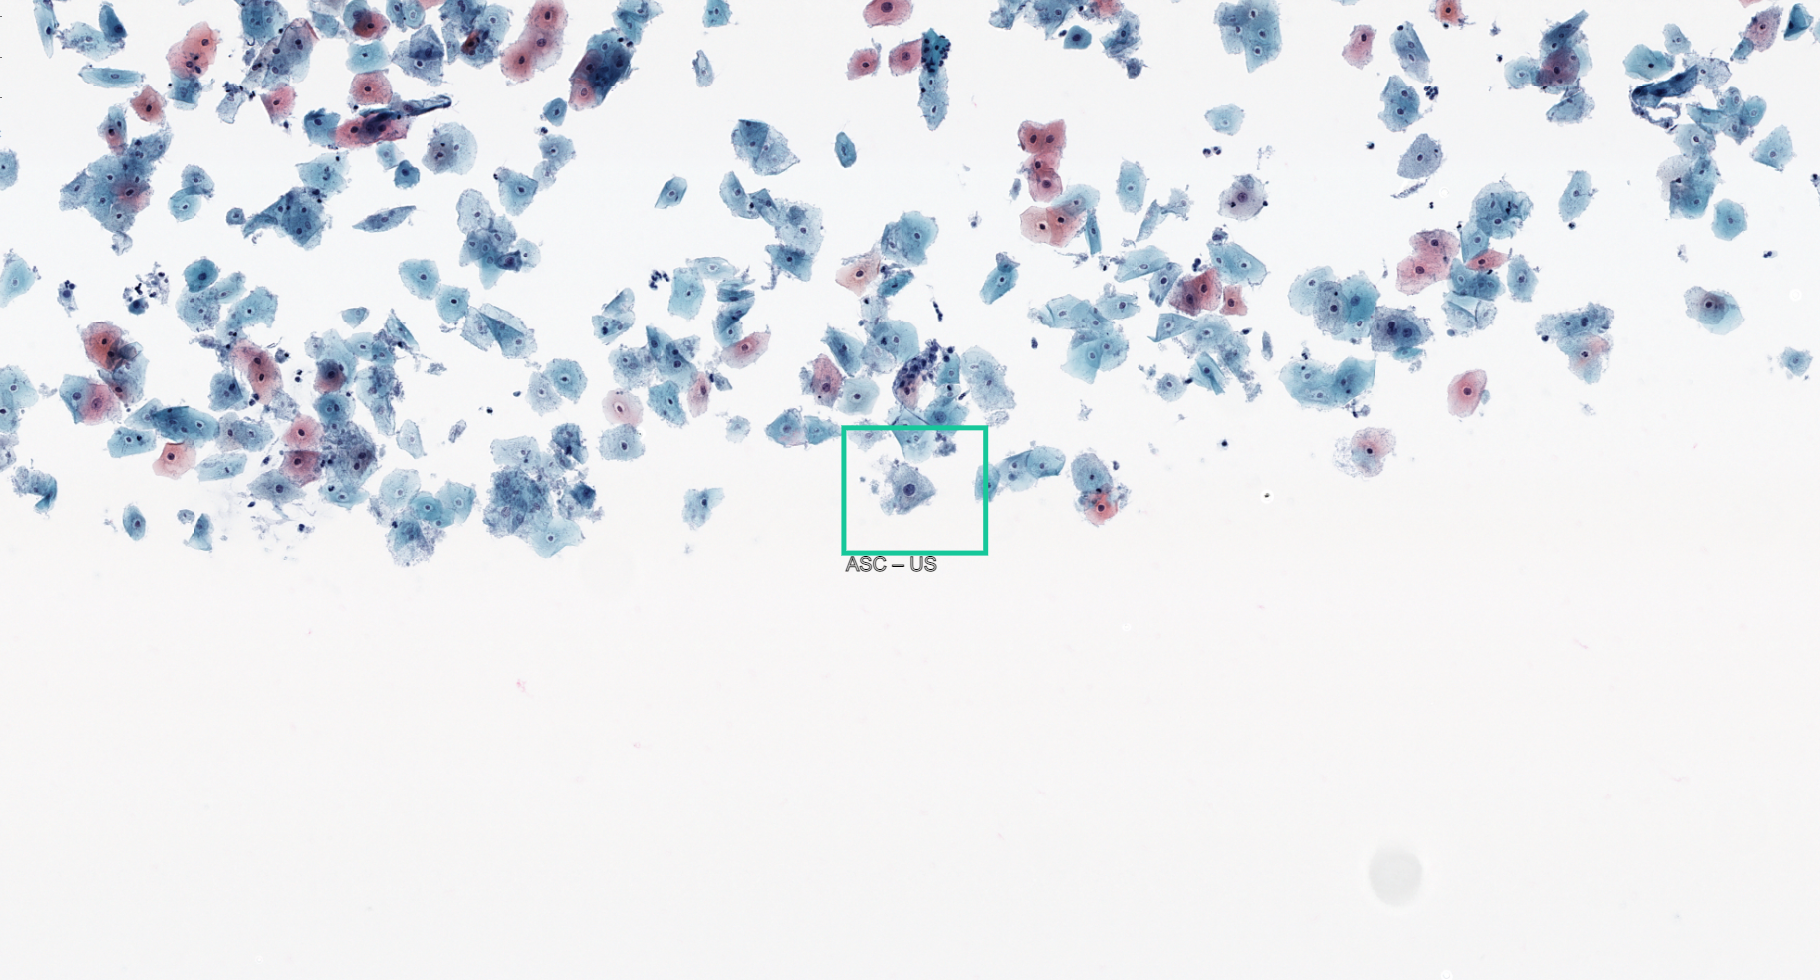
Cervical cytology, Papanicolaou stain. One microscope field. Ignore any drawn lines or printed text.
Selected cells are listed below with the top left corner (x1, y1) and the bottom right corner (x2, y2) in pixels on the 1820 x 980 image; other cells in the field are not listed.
Squamous cell(s) with a perinuclear halo at x1=461, y1=140, x2=578, y2=240
Squamous cell(s) with a perinuclear halo at x1=541, y1=343, x2=696, y2=469
ASC-US at x1=844, y1=428, x2=986, y2=553
Squamous cell(s) with a perinuclear halo at x1=1076, y1=136, x2=1186, y2=241